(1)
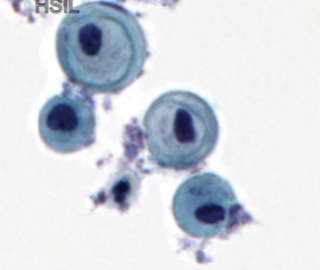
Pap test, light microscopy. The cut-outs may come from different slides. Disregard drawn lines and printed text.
Read as parabasal cell(s).
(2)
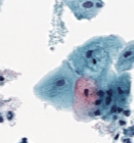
Intermediate squamous cell(s).
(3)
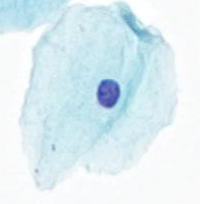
Intermediate squamous cell(s).
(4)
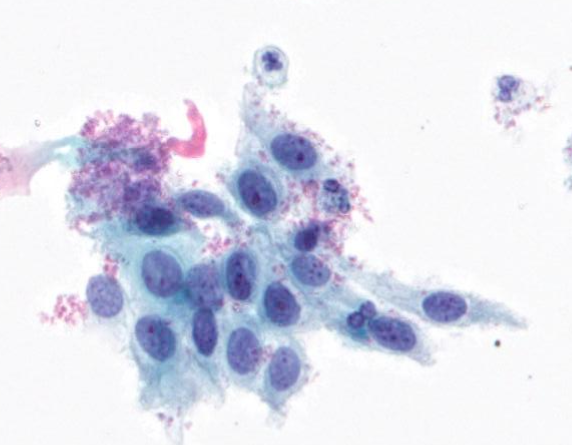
Squamous metaplasia.
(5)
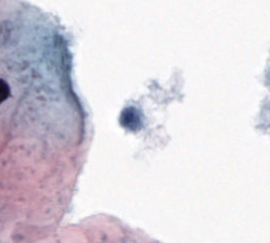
Trichomonas vaginalis.
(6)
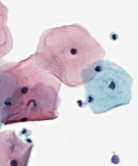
The finding here is superficial squamous cell(s).